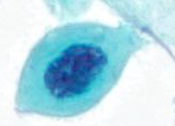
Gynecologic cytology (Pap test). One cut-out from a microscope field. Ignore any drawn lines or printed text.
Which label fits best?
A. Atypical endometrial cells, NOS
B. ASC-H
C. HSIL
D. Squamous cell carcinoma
B. ASC-H